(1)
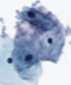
Papanicolaou-stained cervical cytology.
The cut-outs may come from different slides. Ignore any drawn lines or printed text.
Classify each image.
The finding here is shift in flora suggestive of bacterial vaginosis.
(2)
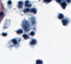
Read as Trichomonas vaginalis.
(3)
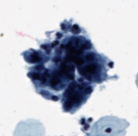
The finding here is endocervical cell(s).
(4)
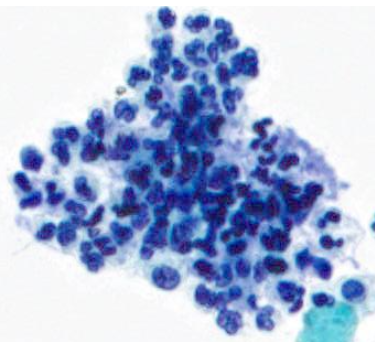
Interpretation: polymorphonuclear neutrophil(s).
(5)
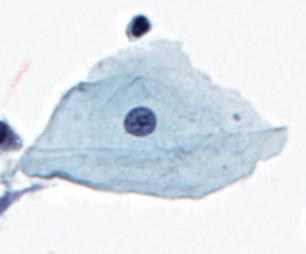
Read as intermediate squamous cell(s).
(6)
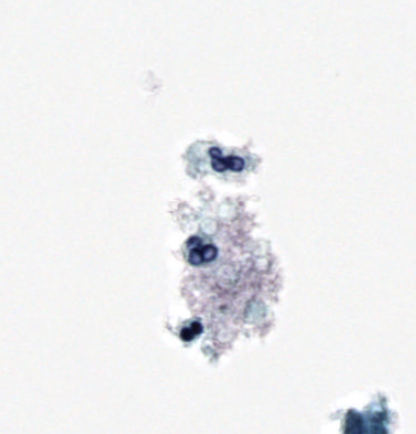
Polymorphonuclear neutrophil(s).
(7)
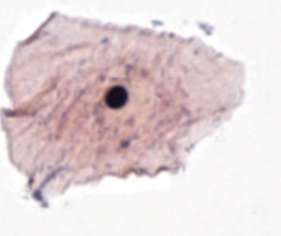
Superficial squamous cell(s). Category: normal cellular component.
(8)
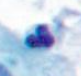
Polymorphonuclear neutrophil(s).